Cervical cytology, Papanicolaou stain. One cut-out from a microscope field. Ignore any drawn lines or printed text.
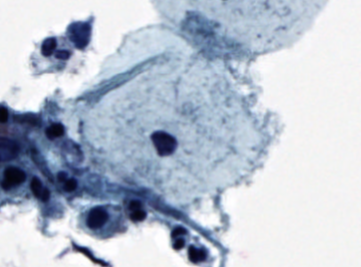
This shows superficial squamous cell(s).